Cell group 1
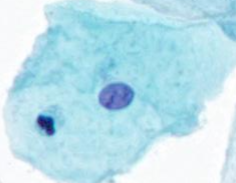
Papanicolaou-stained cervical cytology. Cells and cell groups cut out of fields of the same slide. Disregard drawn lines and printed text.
Read as intermediate squamous cell(s).
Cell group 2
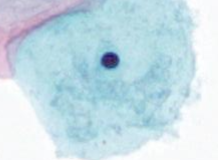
Interpretation: superficial squamous cell(s).